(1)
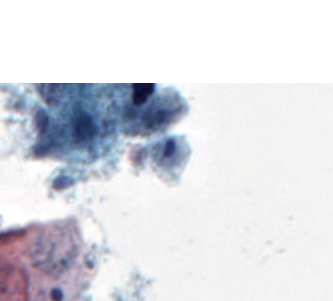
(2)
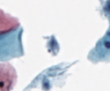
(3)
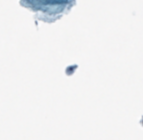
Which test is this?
Gynecologic cytology (Pap test).
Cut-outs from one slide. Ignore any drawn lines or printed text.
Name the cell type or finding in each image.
Image 1: Trichomonas vaginalis
Image 2: Trichomonas vaginalis
Image 3: Trichomonas vaginalis